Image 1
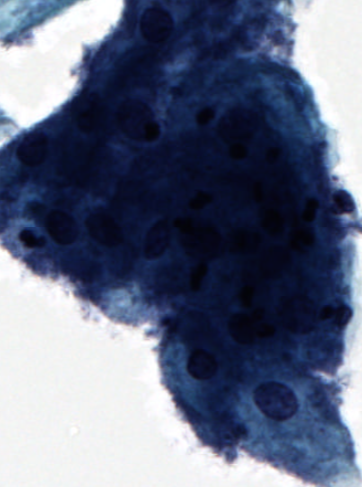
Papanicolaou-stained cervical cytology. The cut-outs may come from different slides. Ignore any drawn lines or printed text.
Seen here: intermediate squamous cell(s) (category: normal cellular component).
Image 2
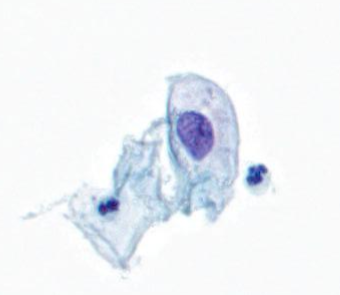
Seen here: LSIL (category: epithelial cell abnormality, squamous).
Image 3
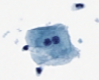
Seen here: intermediate squamous cell(s) (category: normal cellular component).
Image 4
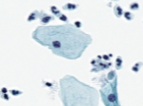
Intermediate squamous cell(s). Category: normal cellular component.
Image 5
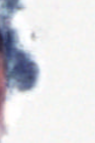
Trichomonas vaginalis.
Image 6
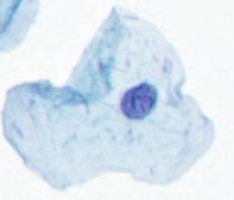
Intermediate squamous cell(s). Category: normal cellular component.
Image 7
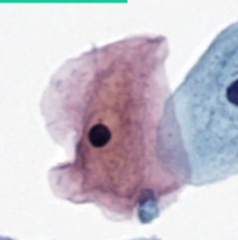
Read as superficial squamous cell(s).
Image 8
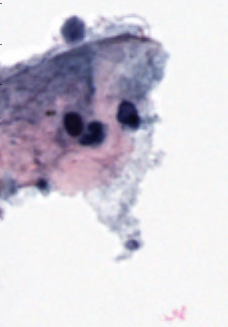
This shows superficial squamous cell(s).